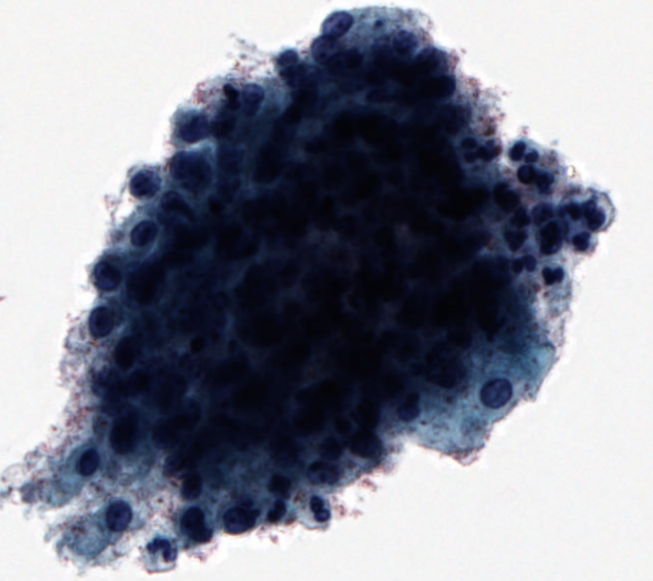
Gynecologic cytology (Pap test).
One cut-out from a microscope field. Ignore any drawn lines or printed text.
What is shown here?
This shows endocervical glandular cell(s).